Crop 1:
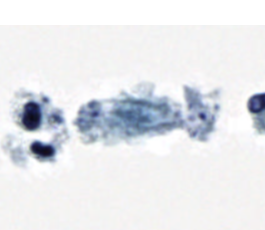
Cervical cytology, Papanicolaou stain.
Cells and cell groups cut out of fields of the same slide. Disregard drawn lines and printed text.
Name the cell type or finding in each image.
Interpretation: Trichomonas vaginalis.
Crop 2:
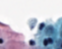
Interpretation: Trichomonas vaginalis.
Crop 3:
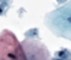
Interpretation: Trichomonas vaginalis.
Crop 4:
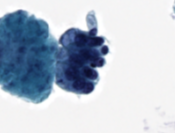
The finding here is endocervical cell(s).